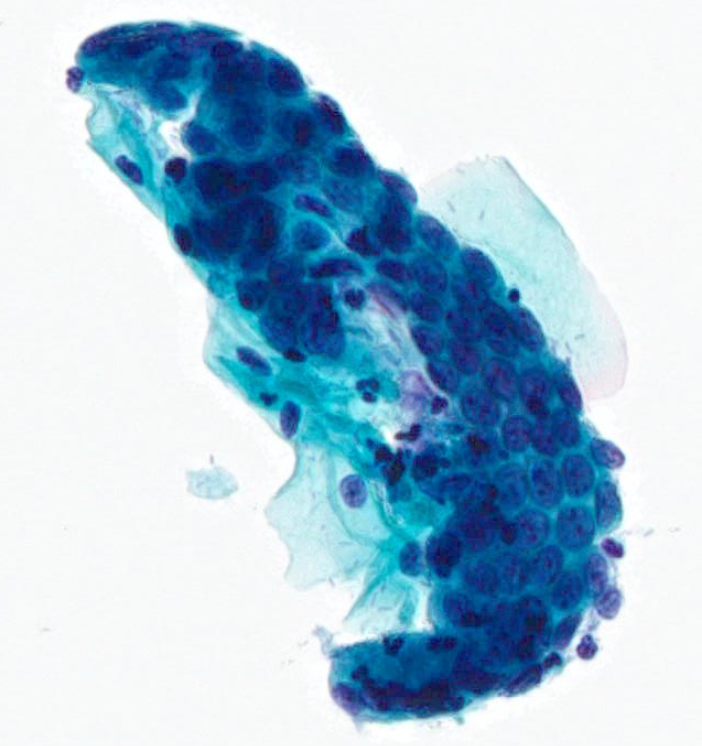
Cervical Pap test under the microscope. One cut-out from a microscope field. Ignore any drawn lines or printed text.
{"finding": "endocervical cell(s)", "category": "normal cellular component"}